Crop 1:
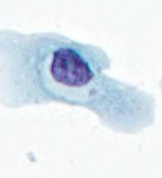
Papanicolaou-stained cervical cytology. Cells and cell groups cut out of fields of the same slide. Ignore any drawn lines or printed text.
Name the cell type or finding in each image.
Interpretation: squamous metaplasia.
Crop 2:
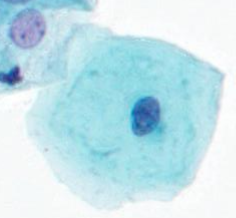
Intermediate squamous cell(s).
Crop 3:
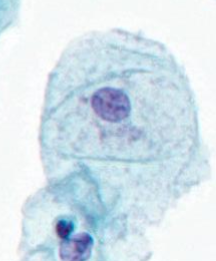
Read as intermediate squamous cell(s).
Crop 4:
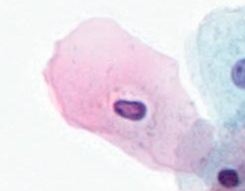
The finding here is superficial squamous cell(s).